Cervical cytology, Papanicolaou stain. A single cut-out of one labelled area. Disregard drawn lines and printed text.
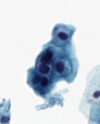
Finding: LSIL
Category: epithelial cell abnormality, squamous